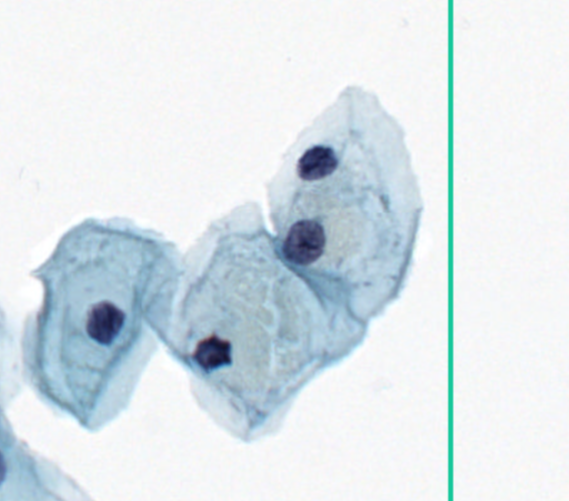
Cervical Pap test under the microscope.
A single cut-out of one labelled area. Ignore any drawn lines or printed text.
Read as intermediate squamous cell(s).